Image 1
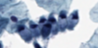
Papanicolaou-stained cervical cytology.
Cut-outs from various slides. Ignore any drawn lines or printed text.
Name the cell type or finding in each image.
Read as endocervical glandular cell(s).
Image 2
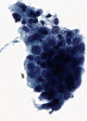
The finding here is HSIL.